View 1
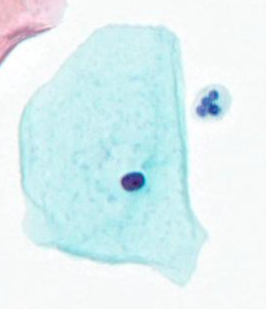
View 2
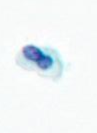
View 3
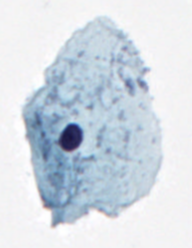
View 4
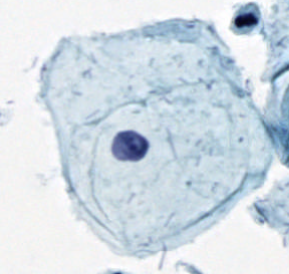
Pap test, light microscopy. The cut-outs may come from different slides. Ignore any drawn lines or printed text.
View 1: superficial squamous cell(s)
View 2: polymorphonuclear neutrophil(s)
View 3: superficial squamous cell(s)
View 4: intermediate squamous cell(s)